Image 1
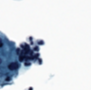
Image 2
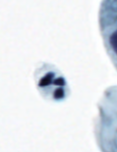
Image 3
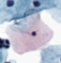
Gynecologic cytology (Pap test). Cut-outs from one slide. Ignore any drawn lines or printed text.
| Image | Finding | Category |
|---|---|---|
| 1 | polymorphonuclear neutrophil(s) | - |
| 2 | polymorphonuclear neutrophil(s) | - |
| 3 | superficial squamous cell(s) | normal cellular component |